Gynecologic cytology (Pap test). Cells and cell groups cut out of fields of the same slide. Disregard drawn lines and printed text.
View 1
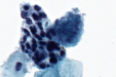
Neutrophil(s).
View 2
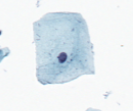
Read as intermediate squamous cell(s).
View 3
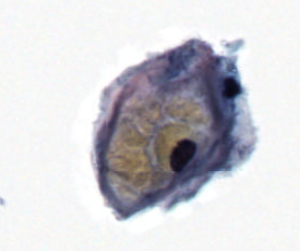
Superficial squamous cell(s). Category: normal cellular component.